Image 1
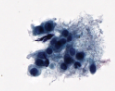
Cervical cytology, Papanicolaou stain.
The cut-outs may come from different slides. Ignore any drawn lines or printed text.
Finding: ASC-H
Category: epithelial cell abnormality, squamous
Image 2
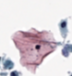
Finding: superficial squamous cell(s)
Category: normal cellular component
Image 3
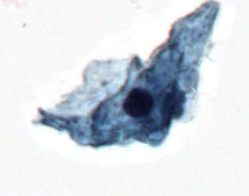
Finding: intermediate squamous cell(s)
Category: normal cellular component
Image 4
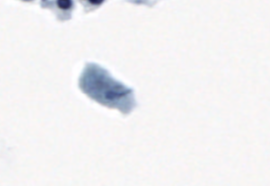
Finding: Trichomonas vaginalis
Category: organism